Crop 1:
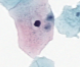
Cervical cytology, Papanicolaou stain.
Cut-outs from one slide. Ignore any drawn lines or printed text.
{"finding": "superficial squamous cell(s)", "category": "normal cellular component"}
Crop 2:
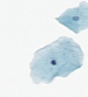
{"finding": "superficial squamous cell(s)", "category": "normal cellular component"}